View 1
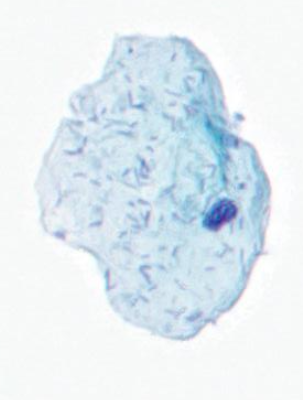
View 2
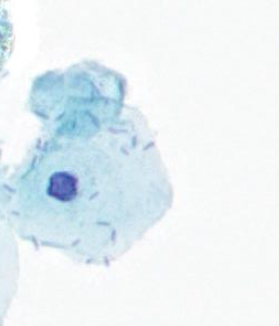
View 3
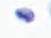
Gynecologic cytology (Pap test).
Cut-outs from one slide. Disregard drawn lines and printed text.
View 1: superficial squamous cell(s)
View 2: intermediate squamous cell(s)
View 3: lymphocyte(s)